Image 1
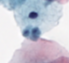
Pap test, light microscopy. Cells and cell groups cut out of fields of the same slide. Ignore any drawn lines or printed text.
Read as Trichomonas vaginalis.
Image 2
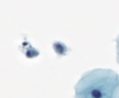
Read as Trichomonas vaginalis.
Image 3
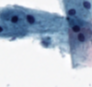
Trichomonas vaginalis. Category: organism.
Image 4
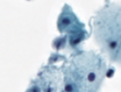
Trichomonas vaginalis.
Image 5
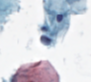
The finding here is Trichomonas vaginalis.